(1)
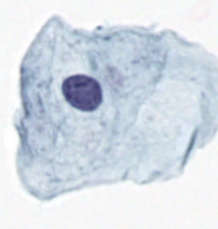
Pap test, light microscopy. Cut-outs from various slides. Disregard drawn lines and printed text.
Finding: intermediate squamous cell(s)
Category: normal cellular component
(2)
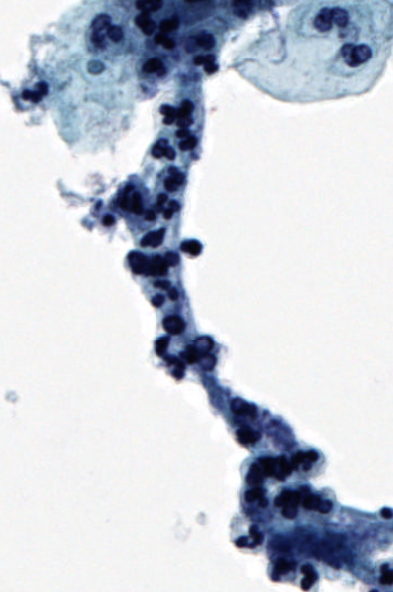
Finding: polymorphonuclear neutrophil(s)
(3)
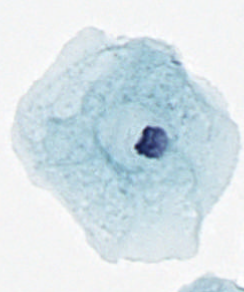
Finding: intermediate squamous cell(s)
Category: normal cellular component
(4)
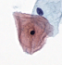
Finding: superficial squamous cell(s)
Category: normal cellular component
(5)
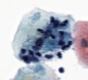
Finding: polymorphonuclear neutrophil(s)
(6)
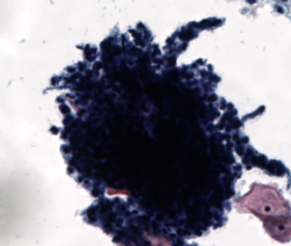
Finding: adenocarcinoma in situ (AIS)
Category: epithelial cell abnormality, glandular
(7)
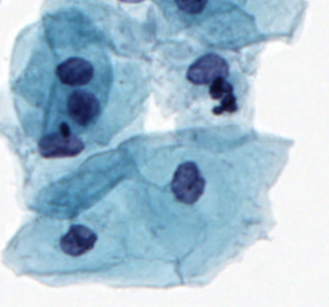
Finding: intermediate squamous cell(s)
Category: normal cellular component
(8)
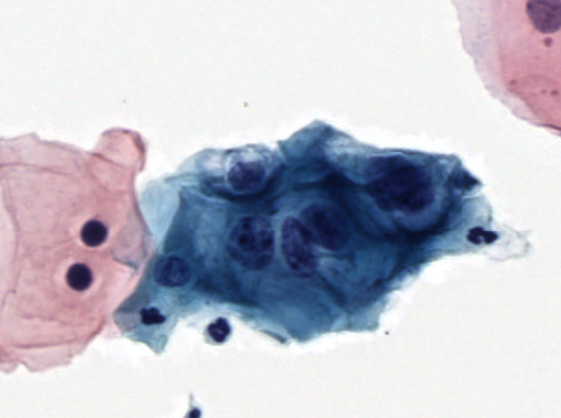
Finding: LSIL
Category: epithelial cell abnormality, squamous